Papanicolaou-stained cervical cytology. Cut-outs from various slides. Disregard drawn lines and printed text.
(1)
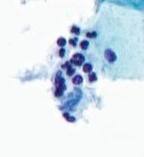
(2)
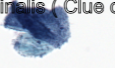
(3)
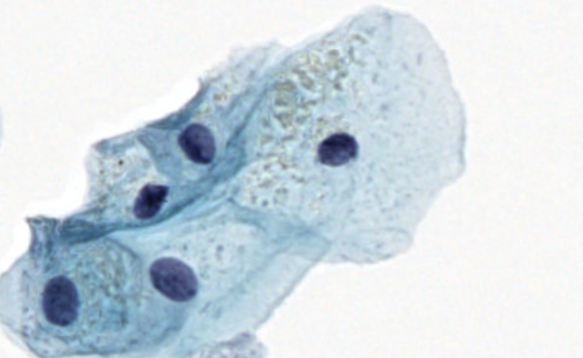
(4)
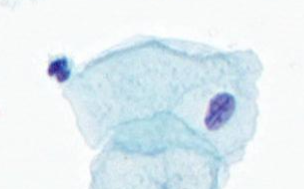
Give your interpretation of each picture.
Image 1: polymorphonuclear neutrophil(s)
Image 2: Gardnerella vaginalis (shift in flora suggestive of bacterial vaginosis)
Image 3: intermediate squamous cell(s)
Image 4: intermediate squamous cell(s)